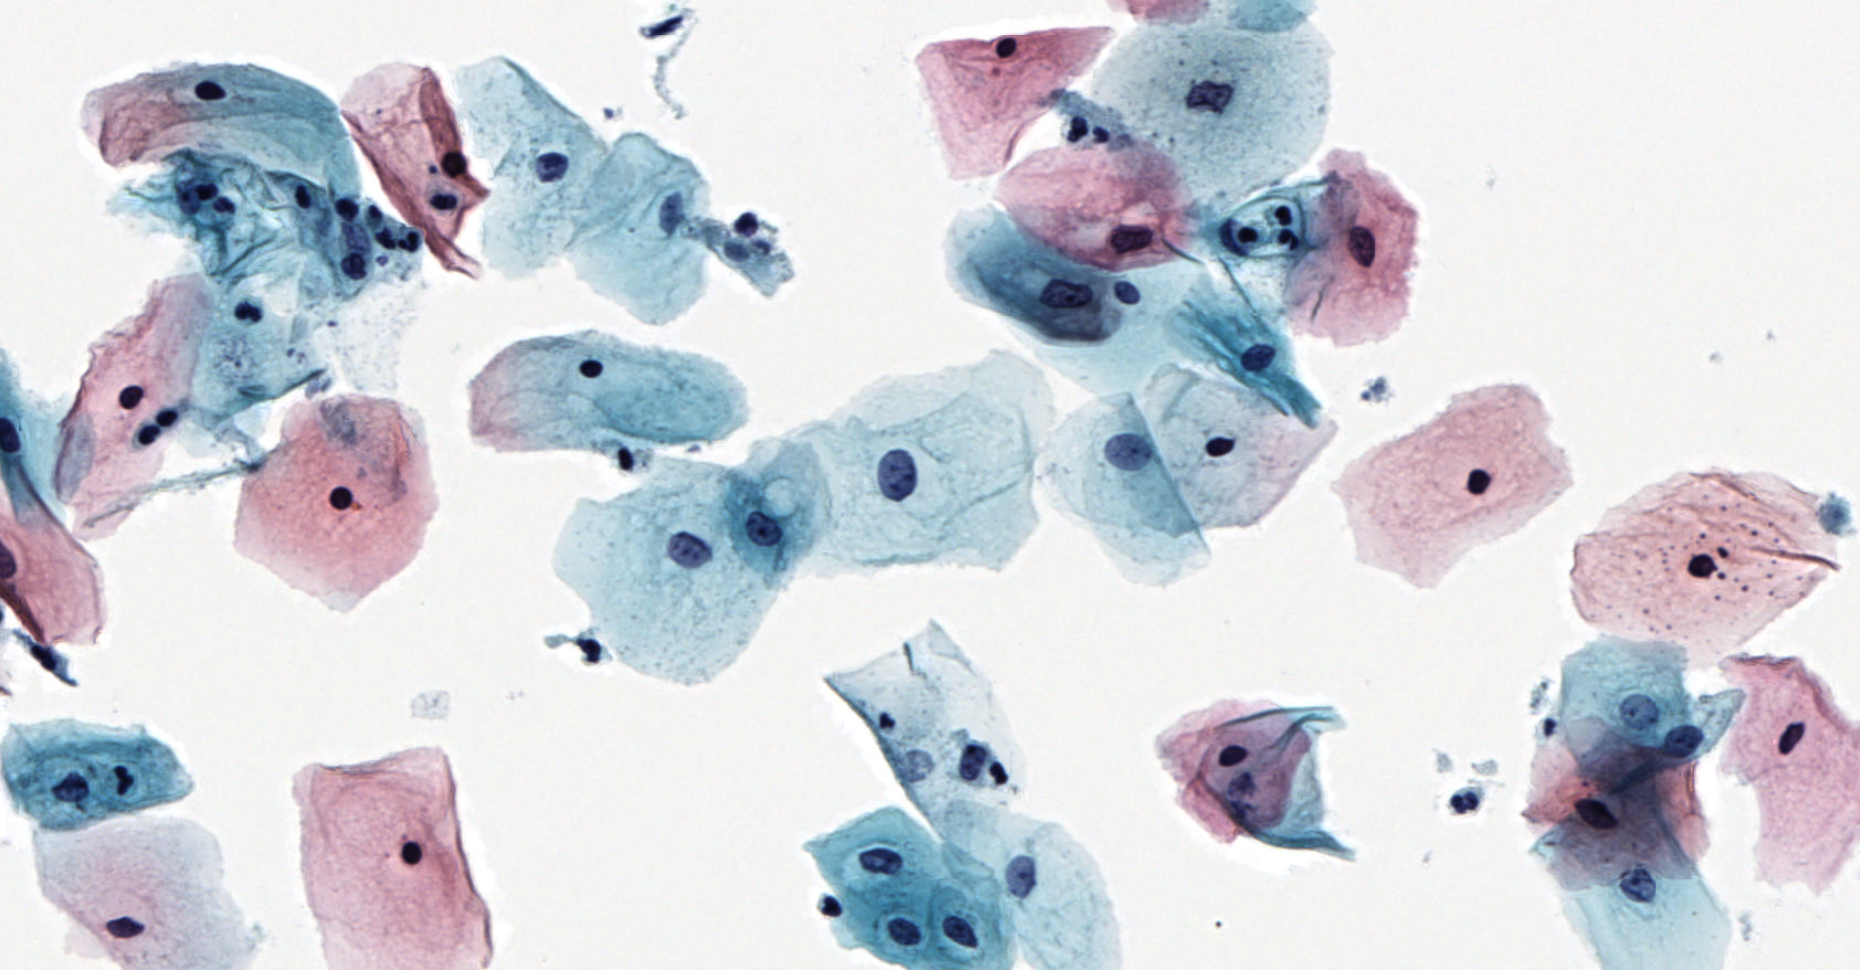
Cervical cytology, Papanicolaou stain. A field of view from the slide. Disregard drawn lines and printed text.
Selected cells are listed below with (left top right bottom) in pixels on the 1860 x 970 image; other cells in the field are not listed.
1. Superficial squamous cell(s): (197 368 498 635)
2. Intermediate squamous cell(s): (719 314 1093 631)
3. Superficial squamous cell(s): (1292 368 1634 651)